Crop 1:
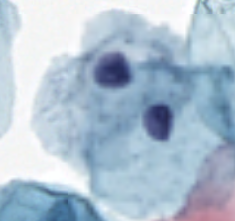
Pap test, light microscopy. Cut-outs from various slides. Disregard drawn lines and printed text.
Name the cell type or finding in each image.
The finding here is intermediate squamous cell(s).
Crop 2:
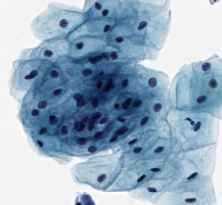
Seen here: atypical squamous cells of undetermined significance (ASC-US) (category: epithelial cell abnormality, squamous).
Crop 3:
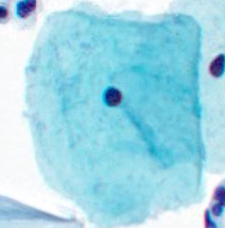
Seen here: superficial squamous cell(s) (category: normal cellular component).
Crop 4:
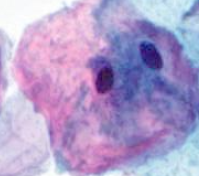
Shift in flora suggestive of bacterial vaginosis.
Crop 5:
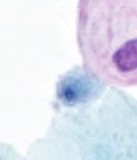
Seen here: Trichomonas vaginalis (category: organism).
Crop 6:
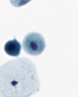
Squamous metaplasia. Category: non-neoplastic finding.
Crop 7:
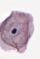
Superficial squamous cell(s).
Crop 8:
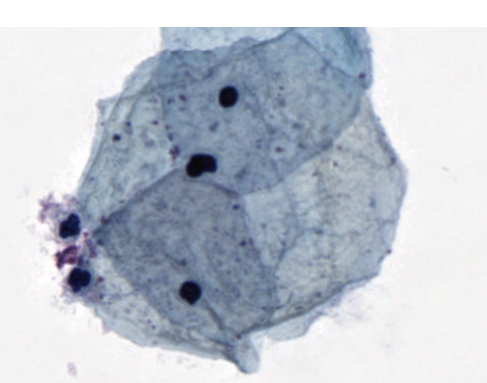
The finding here is superficial squamous cell(s).